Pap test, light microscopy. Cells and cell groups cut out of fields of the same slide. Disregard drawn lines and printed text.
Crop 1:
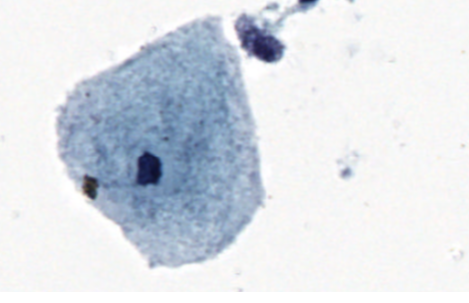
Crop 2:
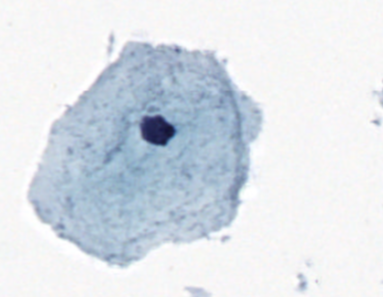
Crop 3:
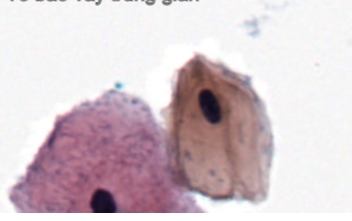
Crop 1: superficial squamous cell(s)
Crop 2: superficial squamous cell(s)
Crop 3: superficial squamous cell(s)